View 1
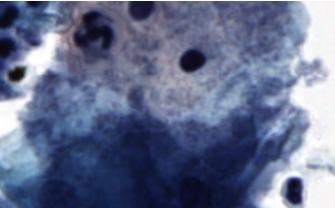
Gynecologic cytology (Pap test).
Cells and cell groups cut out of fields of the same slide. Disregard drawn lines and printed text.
Finding: shift in flora suggestive of bacterial vaginosis
Category: organism
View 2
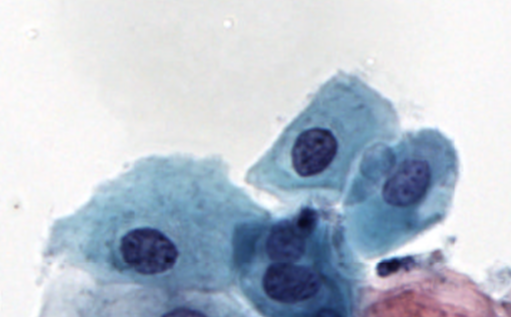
Finding: ASC-US
Category: epithelial cell abnormality, squamous
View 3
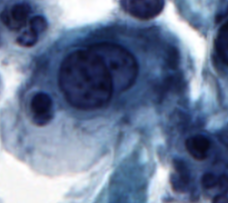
Finding: ASC-H
Category: epithelial cell abnormality, squamous
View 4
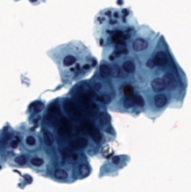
Finding: low-grade squamous intraepithelial lesion (LSIL)
Category: epithelial cell abnormality, squamous
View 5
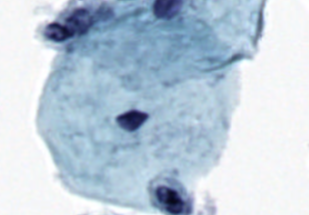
Finding: superficial squamous cell(s)
Category: normal cellular component